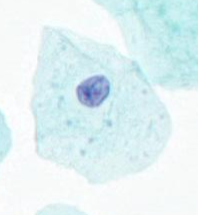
Cervical Pap test under the microscope.
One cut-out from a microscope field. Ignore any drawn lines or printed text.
Intermediate squamous cell(s).